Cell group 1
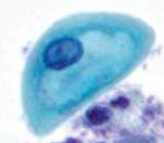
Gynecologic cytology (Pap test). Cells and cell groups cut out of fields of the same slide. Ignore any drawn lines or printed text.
This shows ASC-H.
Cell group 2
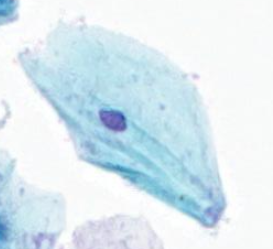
Seen here: superficial squamous cell(s) (category: normal cellular component).
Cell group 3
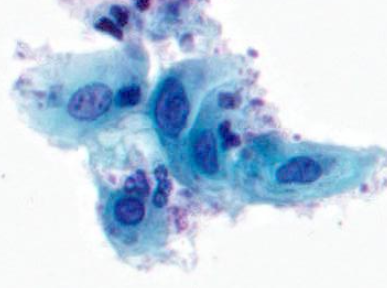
Read as ASC-H.
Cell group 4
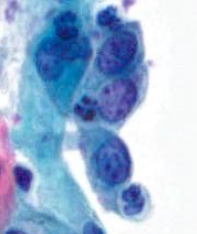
ASC-H. Category: epithelial cell abnormality, squamous.
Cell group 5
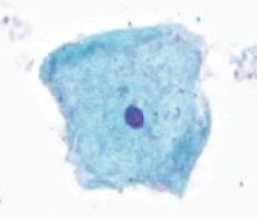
Superficial squamous cell(s). Category: normal cellular component.
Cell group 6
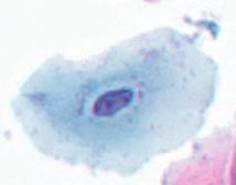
Interpretation: atypical squamous cells of undetermined significance (ASC-US).